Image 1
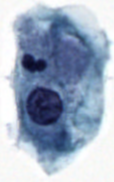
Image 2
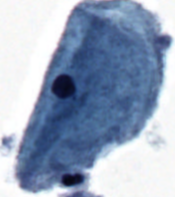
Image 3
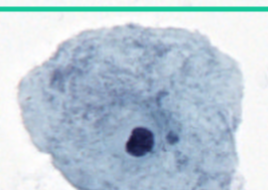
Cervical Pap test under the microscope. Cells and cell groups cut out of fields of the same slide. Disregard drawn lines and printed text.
{"image_1": "intermediate squamous cell(s)", "image_2": "Gardnerella vaginalis", "image_3": "intermediate squamous cell(s)"}